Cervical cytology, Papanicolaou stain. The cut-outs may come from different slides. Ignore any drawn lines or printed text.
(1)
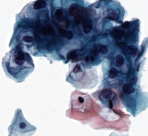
Interpretation: LSIL.
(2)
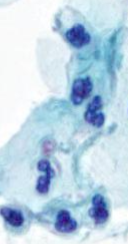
This shows neutrophil(s).
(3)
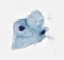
Intermediate squamous cell(s).
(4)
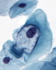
The finding here is LSIL.
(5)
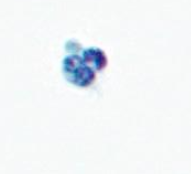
Interpretation: neutrophil(s).
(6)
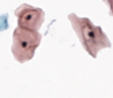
Interpretation: superficial squamous cell(s).